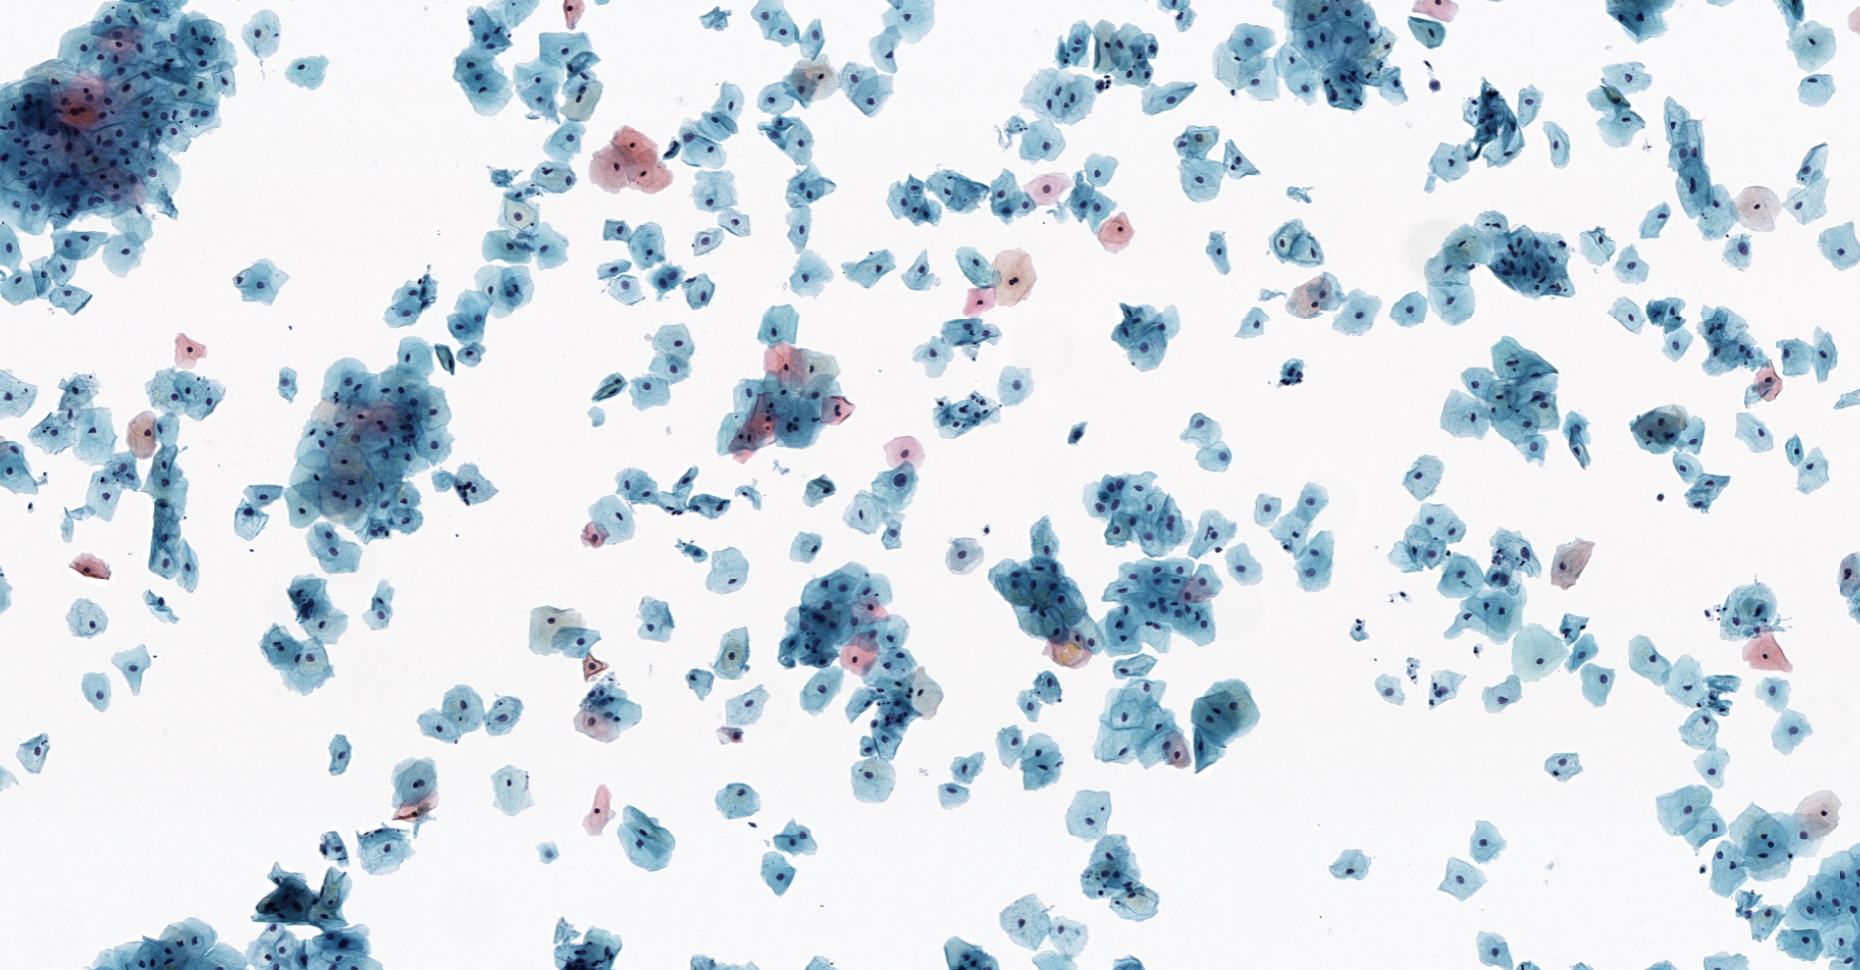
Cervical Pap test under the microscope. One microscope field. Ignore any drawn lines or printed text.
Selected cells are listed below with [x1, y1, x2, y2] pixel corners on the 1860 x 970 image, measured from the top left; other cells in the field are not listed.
1. Atypical squamous cells of undetermined significance (ASC-US): [802, 378, 876, 437]
2. Atypical squamous cells of undetermined significance (ASC-US): [872, 452, 927, 503]
3. Atypical squamous cells of undetermined significance (ASC-US): [1042, 407, 1105, 457]